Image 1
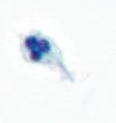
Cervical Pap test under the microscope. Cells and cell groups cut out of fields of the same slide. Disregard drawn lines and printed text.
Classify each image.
Polymorphonuclear neutrophil(s).
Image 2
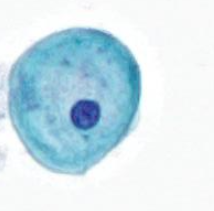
Interpretation: squamous metaplasia.
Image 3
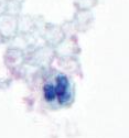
This shows polymorphonuclear neutrophil(s).
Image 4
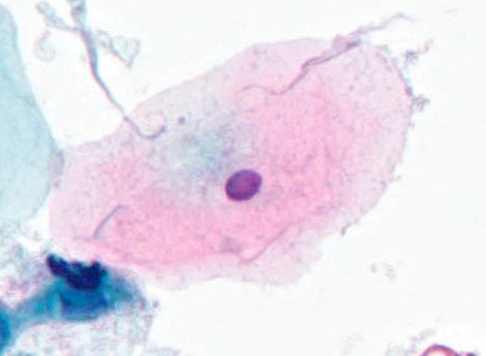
Superficial squamous cell(s). Category: normal cellular component.
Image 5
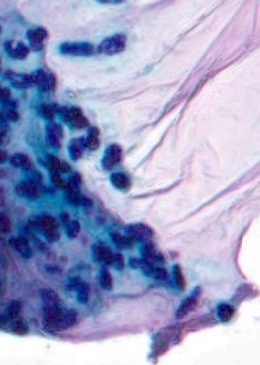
Interpretation: polymorphonuclear neutrophil(s).